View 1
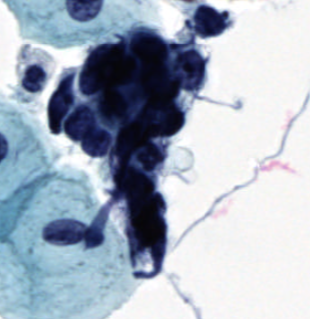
Cervical cytology, Papanicolaou stain.
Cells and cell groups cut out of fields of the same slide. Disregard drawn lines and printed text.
This shows atypical squamous cells, cannot exclude HSIL (ASC-H).
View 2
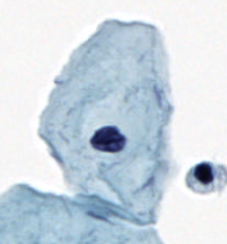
Seen here: intermediate squamous cell(s) (category: normal cellular component).
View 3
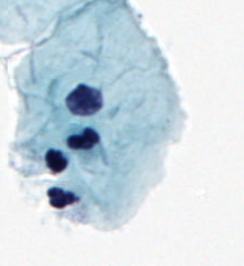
Read as intermediate squamous cell(s).
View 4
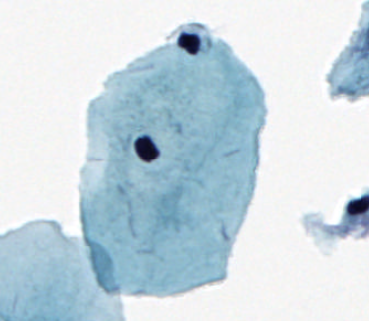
Superficial squamous cell(s). Category: normal cellular component.
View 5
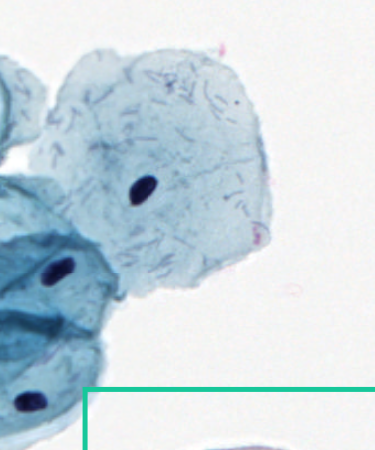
Intermediate squamous cell(s). Category: normal cellular component.
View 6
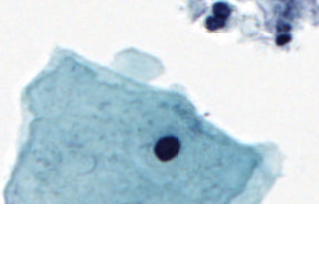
Read as intermediate squamous cell(s).